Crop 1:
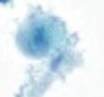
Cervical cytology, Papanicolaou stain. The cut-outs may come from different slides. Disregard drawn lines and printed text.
{"finding": "Trichomonas vaginalis", "category": "organism"}
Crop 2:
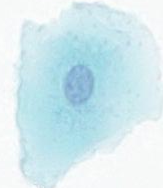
{"finding": "intermediate squamous cell(s)", "category": "normal cellular component"}
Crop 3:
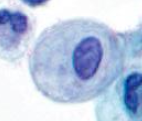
{"finding": "ASC-H", "category": "epithelial cell abnormality, squamous"}
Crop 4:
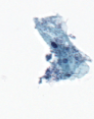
{"finding": "Gardnerella vaginalis", "category": "organism"}